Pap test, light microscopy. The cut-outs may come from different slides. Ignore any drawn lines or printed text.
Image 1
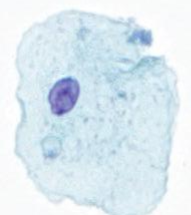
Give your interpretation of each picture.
Read as intermediate squamous cell(s).
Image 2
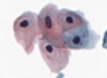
The finding here is keratotic change.
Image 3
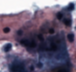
Shift in flora suggestive of bacterial vaginosis. Category: organism.